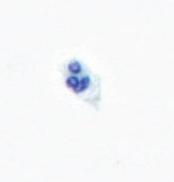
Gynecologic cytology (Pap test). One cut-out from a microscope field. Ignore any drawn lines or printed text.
Read as neutrophil(s).